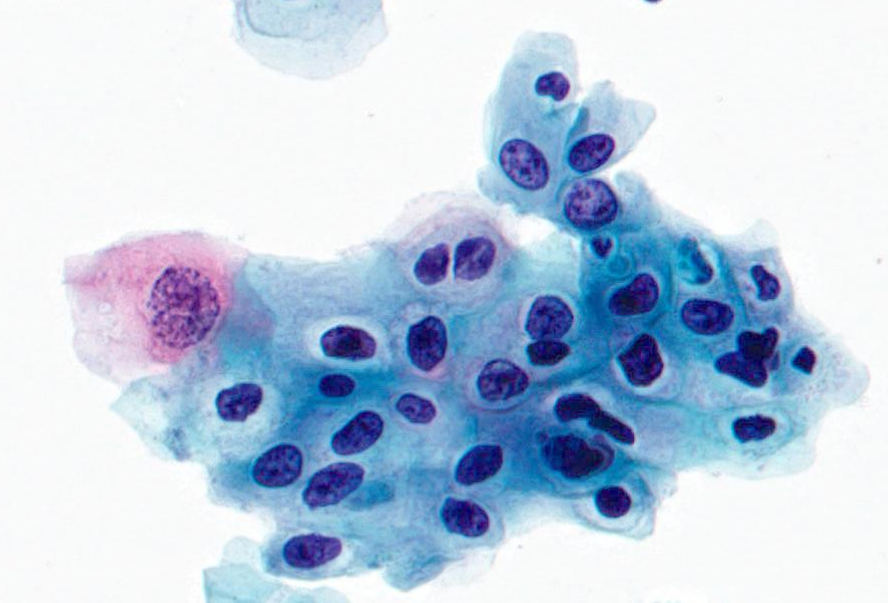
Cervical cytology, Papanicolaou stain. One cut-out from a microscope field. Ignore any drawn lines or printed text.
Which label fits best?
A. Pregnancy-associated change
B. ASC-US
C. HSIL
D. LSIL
D. LSIL